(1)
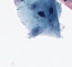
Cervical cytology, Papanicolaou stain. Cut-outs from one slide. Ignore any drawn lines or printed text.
Seen here: Trichomonas vaginalis (category: organism).
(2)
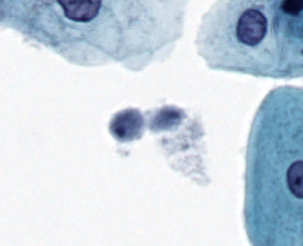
This shows Trichomonas vaginalis.
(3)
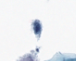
Trichomonas vaginalis.